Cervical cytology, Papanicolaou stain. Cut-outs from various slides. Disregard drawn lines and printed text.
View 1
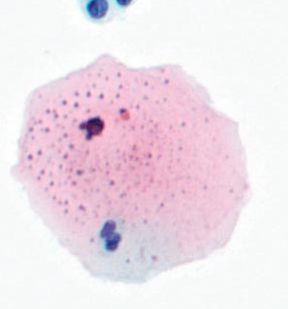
Superficial squamous cell(s).
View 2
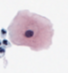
Superficial squamous cell(s).
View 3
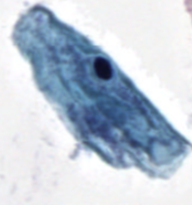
Read as superficial squamous cell(s).
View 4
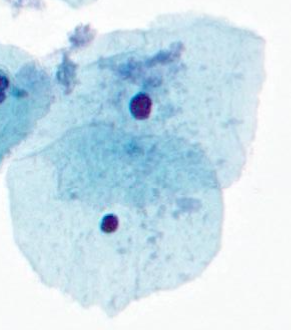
Read as superficial squamous cell(s).
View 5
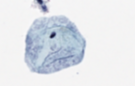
Gardnerella vaginalis (shift in flora suggestive of bacterial vaginosis). Category: organism.
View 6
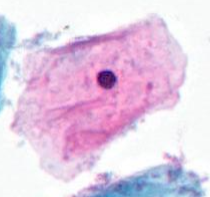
Superficial squamous cell(s). Category: normal cellular component.